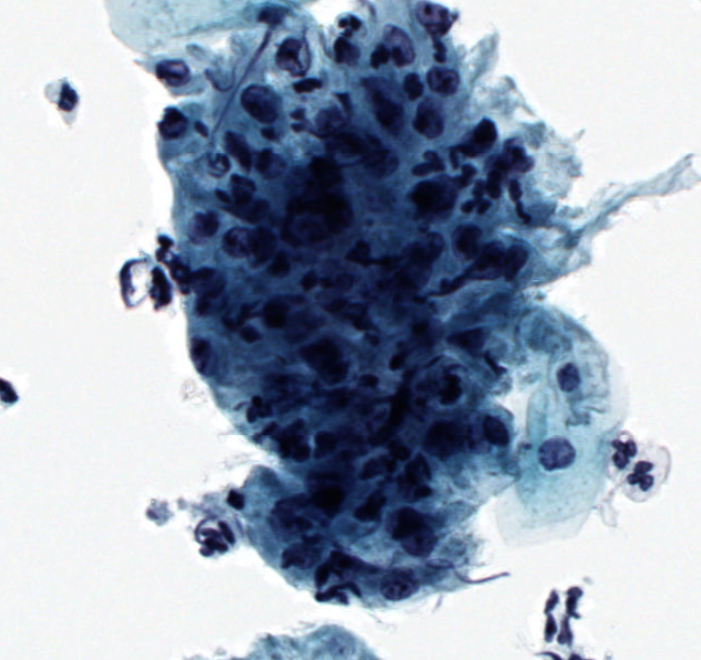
Pap test, light microscopy.
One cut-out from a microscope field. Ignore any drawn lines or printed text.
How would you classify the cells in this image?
The finding here is intermediate squamous cell(s).